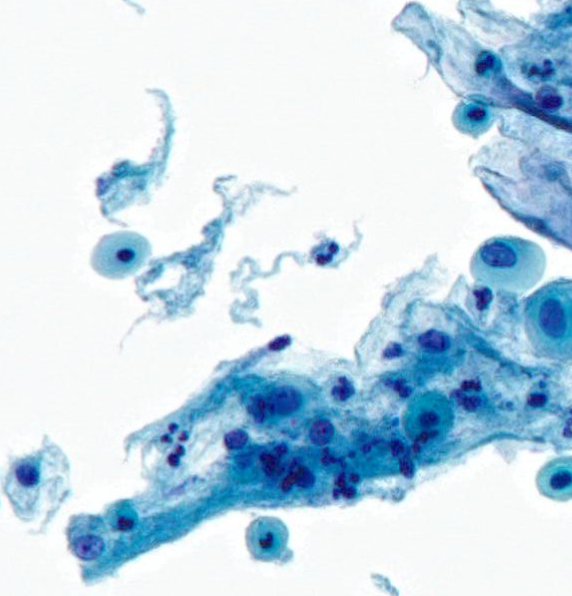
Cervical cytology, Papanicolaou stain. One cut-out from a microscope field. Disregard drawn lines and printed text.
{"finding": "parabasal cell(s)", "category": "normal cellular component"}